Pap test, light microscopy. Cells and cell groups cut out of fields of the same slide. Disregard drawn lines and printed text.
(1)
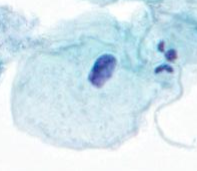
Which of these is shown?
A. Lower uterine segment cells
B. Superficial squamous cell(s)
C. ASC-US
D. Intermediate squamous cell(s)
D. Intermediate squamous cell(s)
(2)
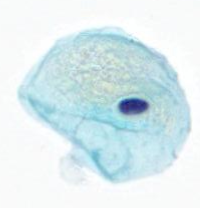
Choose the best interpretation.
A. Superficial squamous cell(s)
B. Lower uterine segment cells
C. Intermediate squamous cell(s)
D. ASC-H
A. Superficial squamous cell(s)
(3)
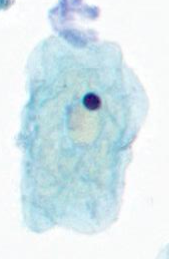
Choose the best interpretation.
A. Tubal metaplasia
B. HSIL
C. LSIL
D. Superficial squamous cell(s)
D. Superficial squamous cell(s)